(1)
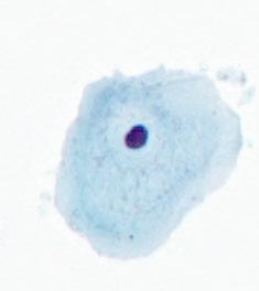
Pap test, light microscopy.
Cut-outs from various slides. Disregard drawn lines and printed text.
Read as superficial squamous cell(s).
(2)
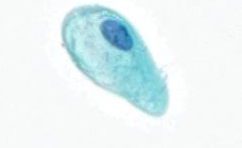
Parabasal cell(s). Category: normal cellular component.
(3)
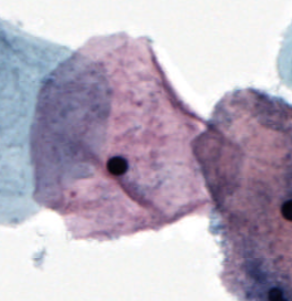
Interpretation: Gardnerella vaginalis.
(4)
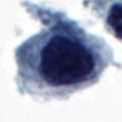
The finding here is HSIL.
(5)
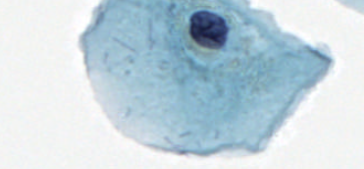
The finding here is intermediate squamous cell(s).
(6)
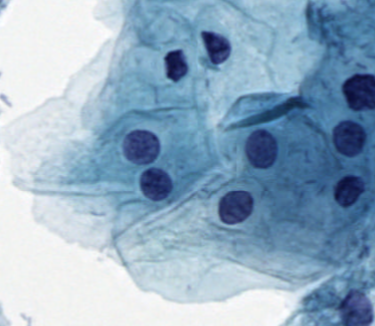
Intermediate squamous cell(s). Category: normal cellular component.